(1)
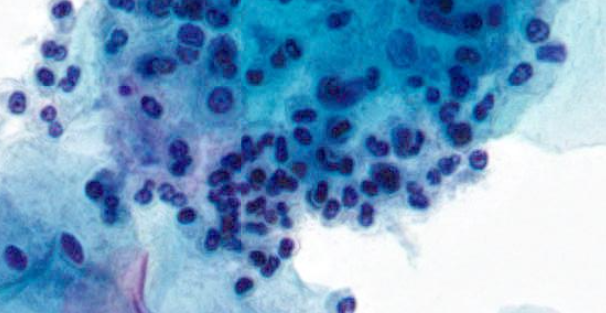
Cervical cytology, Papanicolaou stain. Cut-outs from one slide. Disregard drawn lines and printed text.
Interpretation: polymorphonuclear neutrophil(s).
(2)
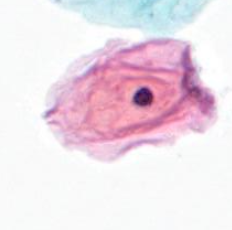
This shows superficial squamous cell(s).
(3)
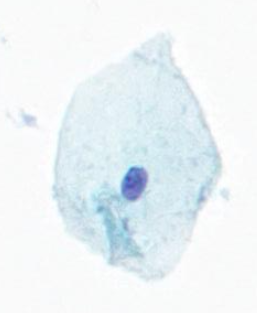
Intermediate squamous cell(s). Category: normal cellular component.
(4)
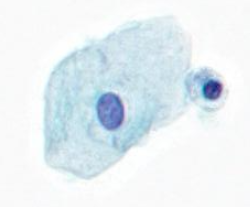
Interpretation: atypical squamous cells of undetermined significance (ASC-US).
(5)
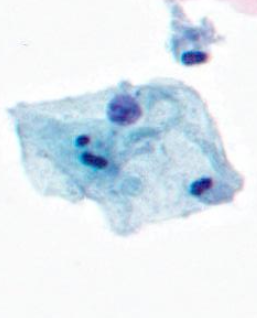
Intermediate squamous cell(s).
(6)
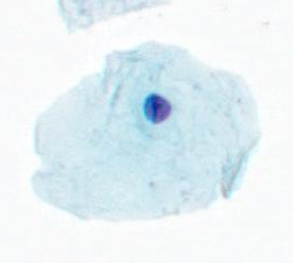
Read as intermediate squamous cell(s).
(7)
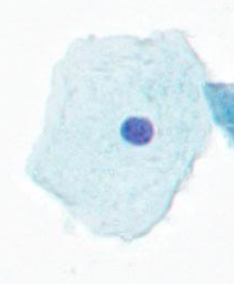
This shows intermediate squamous cell(s).
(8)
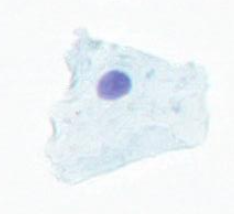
The finding here is intermediate squamous cell(s).